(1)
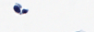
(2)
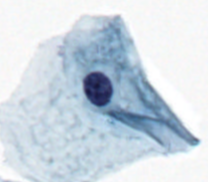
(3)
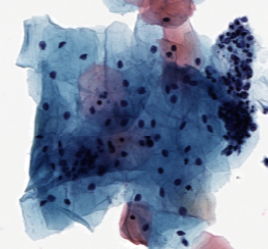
Cervical Pap test under the microscope.
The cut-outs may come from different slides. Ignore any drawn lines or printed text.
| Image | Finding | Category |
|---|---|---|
| 1 | neutrophil(s) | - |
| 2 | intermediate squamous cell(s) | normal cellular component |
| 3 | intermediate squamous cell(s) | normal cellular component |